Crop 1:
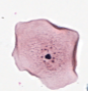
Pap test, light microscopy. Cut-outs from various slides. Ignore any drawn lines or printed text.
Superficial squamous cell(s). Category: normal cellular component.
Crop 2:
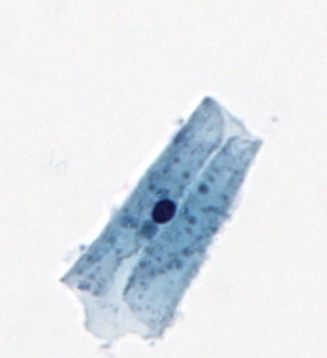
Seen here: superficial squamous cell(s) (category: normal cellular component).